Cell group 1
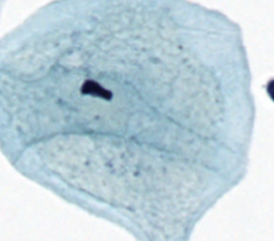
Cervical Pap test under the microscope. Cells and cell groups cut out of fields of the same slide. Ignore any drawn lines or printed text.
Superficial squamous cell(s).
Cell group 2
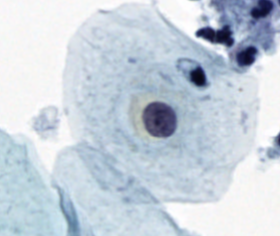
Interpretation: intermediate squamous cell(s).
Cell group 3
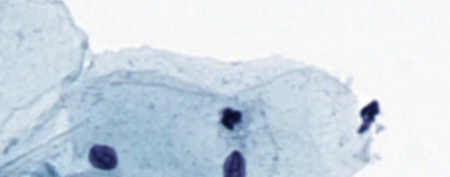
Seen here: intermediate squamous cell(s) (category: normal cellular component).
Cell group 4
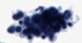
HSIL.
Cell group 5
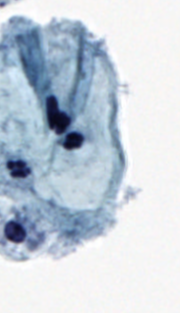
Seen here: superficial squamous cell(s) (category: normal cellular component).